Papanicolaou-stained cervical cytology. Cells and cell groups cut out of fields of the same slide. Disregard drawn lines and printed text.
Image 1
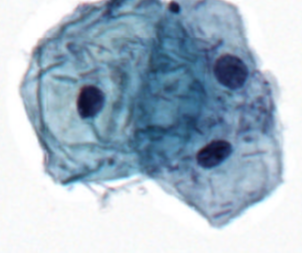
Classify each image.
This shows intermediate squamous cell(s).
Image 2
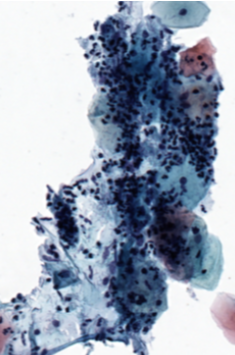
This shows polymorphonuclear neutrophil(s).
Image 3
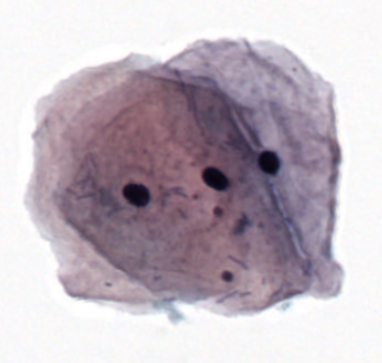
Seen here: superficial squamous cell(s) (category: normal cellular component).
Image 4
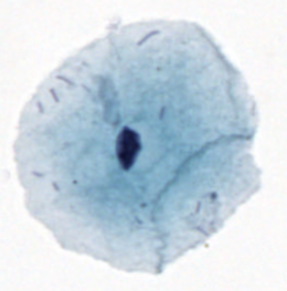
Seen here: superficial squamous cell(s) (category: normal cellular component).
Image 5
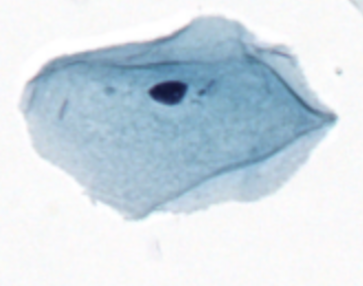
The finding here is superficial squamous cell(s).